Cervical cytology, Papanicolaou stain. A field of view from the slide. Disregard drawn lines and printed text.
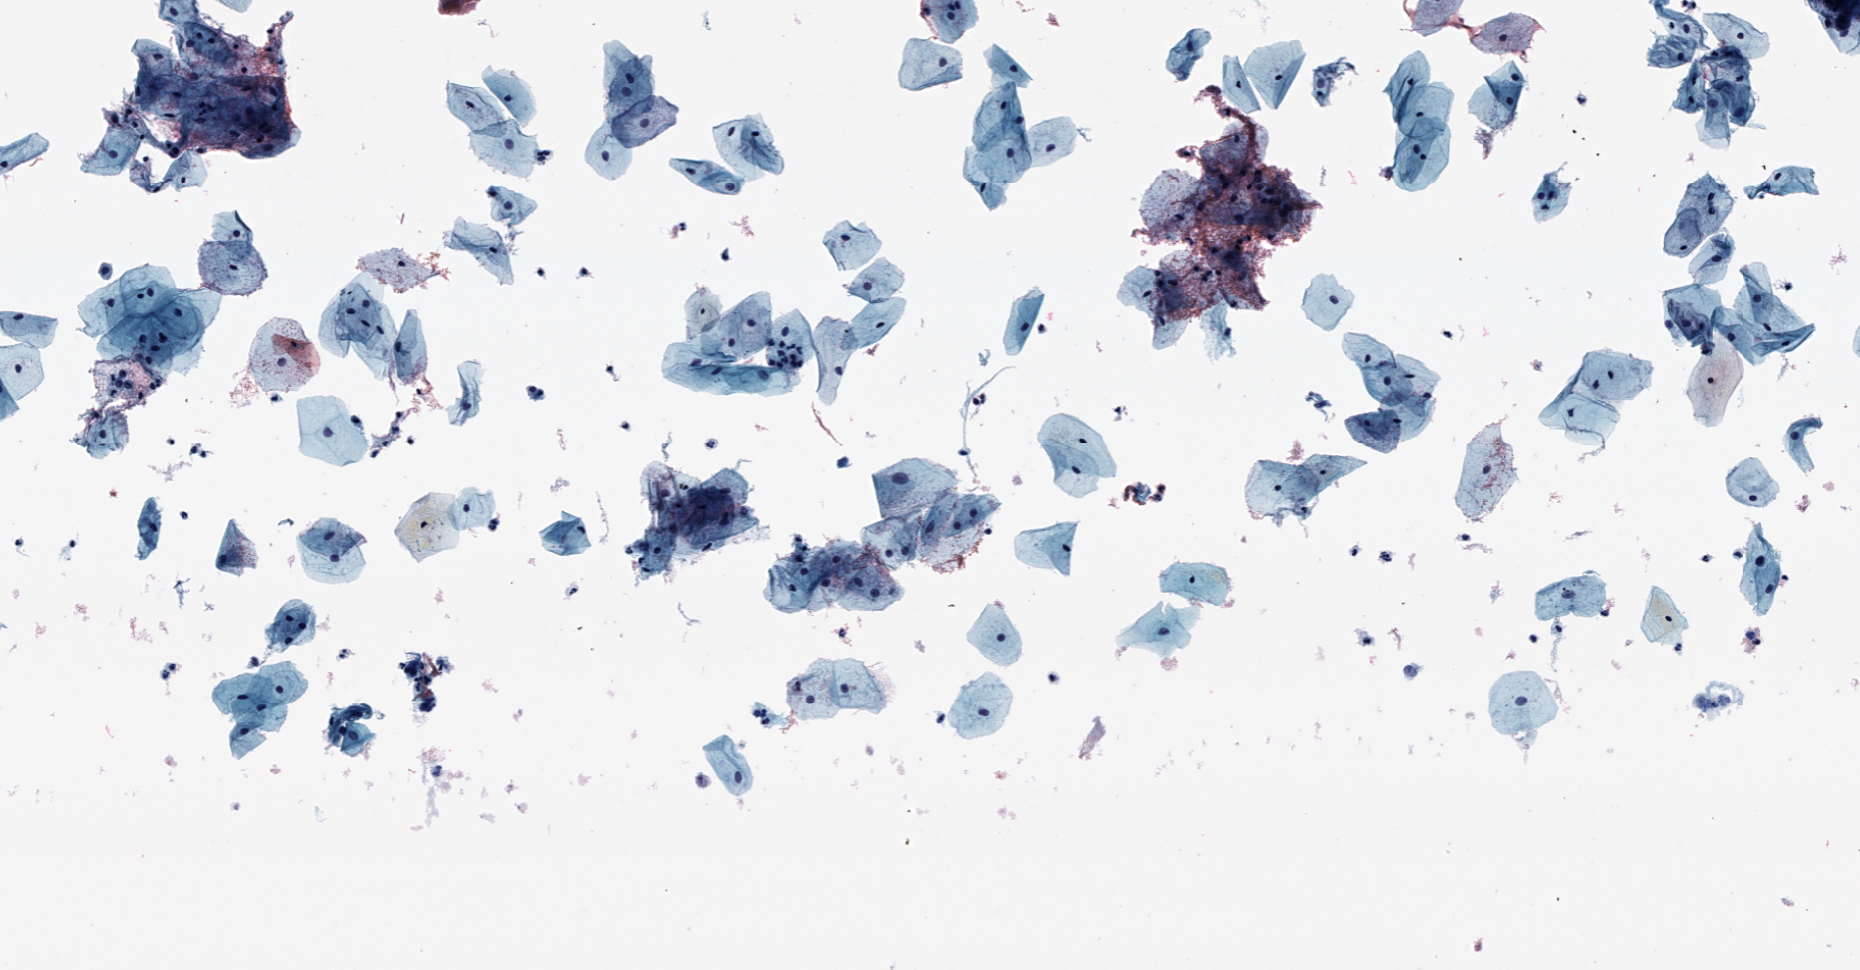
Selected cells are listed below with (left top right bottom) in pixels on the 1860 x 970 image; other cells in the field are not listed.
1. Intermediate squamous cell(s): (199 638 320 770)
2. Intermediate squamous cell(s): (295 474 518 598)
3. Intermediate squamous cell(s): (300 231 463 412)
4. Intermediate squamous cell(s): (435 49 558 198)
5. Intermediate squamous cell(s): (577 29 801 221)
6. Intermediate squamous cell(s): (665 263 910 443)
7. Intermediate squamous cell(s): (928 601 1050 758)
8. Intermediate squamous cell(s): (952 72 1095 221)
9. Intermediate squamous cell(s): (1019 391 1143 517)
10. Intermediate squamous cell(s): (1130 546 1242 676)
11. Intermediate squamous cell(s): (1293 263 1446 471)
12. Intermediate squamous cell(s): (1473 660 1569 761)
13. Intermediate squamous cell(s): (1531 321 1655 474)